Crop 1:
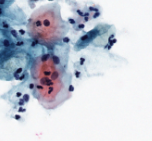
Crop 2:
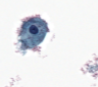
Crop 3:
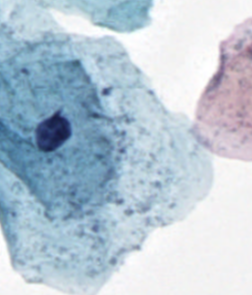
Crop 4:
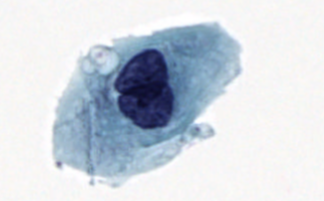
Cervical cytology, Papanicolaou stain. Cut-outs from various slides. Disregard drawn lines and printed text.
Crop 1: keratotic change
Crop 2: squamous metaplasia
Crop 3: intermediate squamous cell(s)
Crop 4: ASC-H